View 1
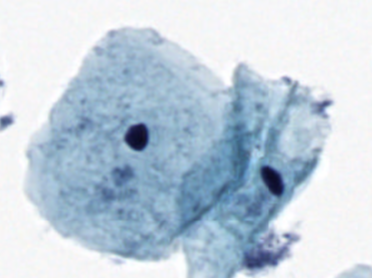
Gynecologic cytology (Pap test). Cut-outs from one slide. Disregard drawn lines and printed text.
{"finding": "superficial squamous cell(s)", "category": "normal cellular component"}
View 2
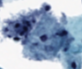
{"finding": "Gardnerella vaginalis", "category": "organism"}
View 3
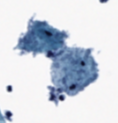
{"finding": "Gardnerella vaginalis", "category": "organism"}
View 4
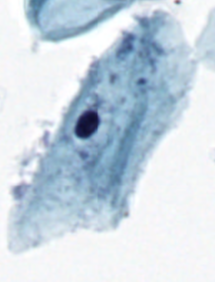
{"finding": "superficial squamous cell(s)", "category": "normal cellular component"}
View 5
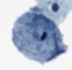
{"finding": "Gardnerella vaginalis", "category": "organism"}
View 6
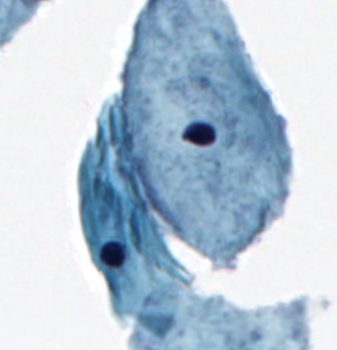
{"finding": "superficial squamous cell(s)", "category": "normal cellular component"}
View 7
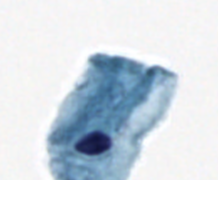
{"finding": "intermediate squamous cell(s)", "category": "normal cellular component"}
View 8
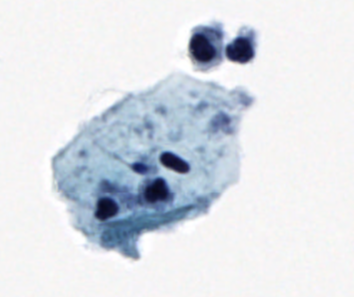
{"finding": "superficial squamous cell(s)", "category": "normal cellular component"}